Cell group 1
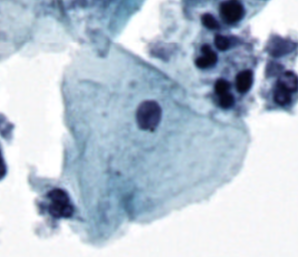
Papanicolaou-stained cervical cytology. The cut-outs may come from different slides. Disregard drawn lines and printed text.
{"finding": "intermediate squamous cell(s)", "category": "normal cellular component"}
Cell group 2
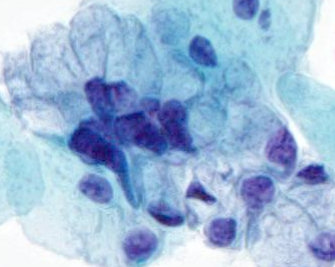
{"finding": "endocervical cell(s)", "category": "normal cellular component"}
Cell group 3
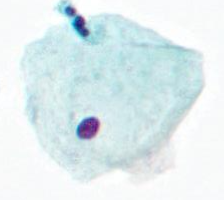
{"finding": "superficial squamous cell(s)", "category": "normal cellular component"}
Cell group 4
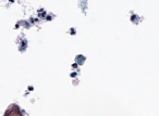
{"finding": "Trichomonas vaginalis", "category": "organism"}
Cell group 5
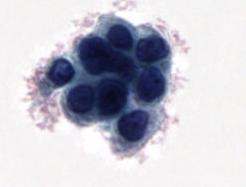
{"finding": "ASC-H", "category": "epithelial cell abnormality, squamous"}